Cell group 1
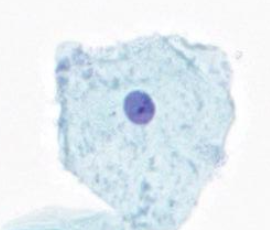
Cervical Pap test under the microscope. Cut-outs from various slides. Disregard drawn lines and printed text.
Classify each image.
Intermediate squamous cell(s). Category: normal cellular component.
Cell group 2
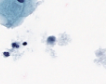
The finding here is Trichomonas vaginalis.
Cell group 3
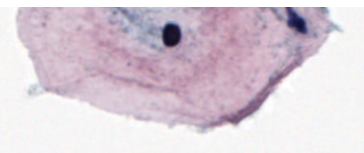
Seen here: superficial squamous cell(s) (category: normal cellular component).
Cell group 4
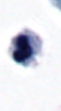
This shows neutrophil(s).